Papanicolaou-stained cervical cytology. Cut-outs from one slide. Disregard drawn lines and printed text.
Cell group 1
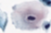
Finding: squamous cell(s) with a perinuclear halo
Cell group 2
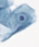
Finding: squamous cell(s) with a perinuclear halo
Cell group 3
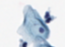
Finding: squamous cell(s) with a perinuclear halo
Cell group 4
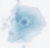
Finding: squamous cell(s) with a perinuclear halo